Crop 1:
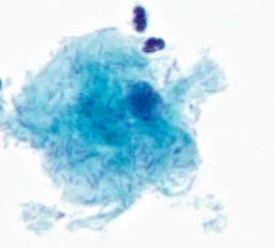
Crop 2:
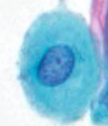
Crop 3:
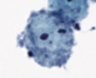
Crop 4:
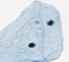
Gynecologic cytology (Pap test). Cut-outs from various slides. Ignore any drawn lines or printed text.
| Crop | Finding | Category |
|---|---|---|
| 1 | Gardnerella vaginalis (shift in flora suggestive of bacterial vaginosis) | organism |
| 2 | parabasal cell(s) | normal cellular component |
| 3 | Gardnerella vaginalis (shift in flora suggestive of bacterial vaginosis) | organism |
| 4 | superficial squamous cell(s) | normal cellular component |